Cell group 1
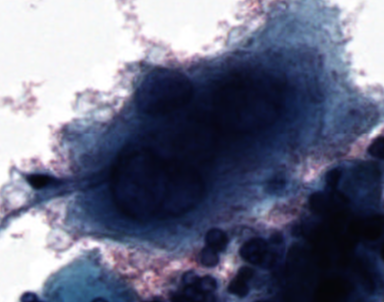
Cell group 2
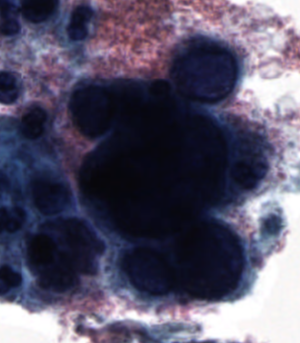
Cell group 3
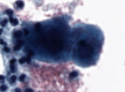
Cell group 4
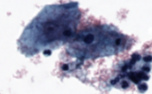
Pap test, light microscopy.
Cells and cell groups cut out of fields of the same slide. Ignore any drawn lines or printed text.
Cell group 1: cellular changes consistent with herpes simplex virus
Cell group 2: cellular changes consistent with herpes simplex virus
Cell group 3: cellular changes consistent with herpes simplex virus
Cell group 4: shift in flora suggestive of bacterial vaginosis